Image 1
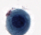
Gynecologic cytology (Pap test).
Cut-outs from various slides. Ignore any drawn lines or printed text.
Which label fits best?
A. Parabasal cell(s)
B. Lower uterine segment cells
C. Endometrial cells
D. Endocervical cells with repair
A. Parabasal cell(s)
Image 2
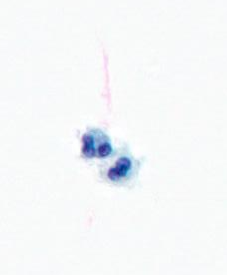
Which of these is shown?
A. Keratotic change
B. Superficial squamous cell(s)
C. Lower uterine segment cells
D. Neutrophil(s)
D. Neutrophil(s)
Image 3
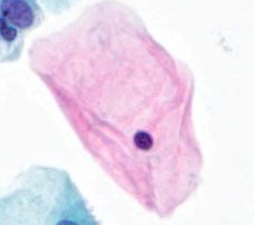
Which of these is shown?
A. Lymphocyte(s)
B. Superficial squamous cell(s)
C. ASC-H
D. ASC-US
B. Superficial squamous cell(s)